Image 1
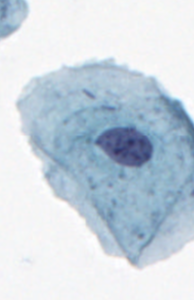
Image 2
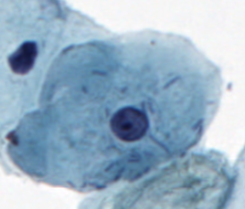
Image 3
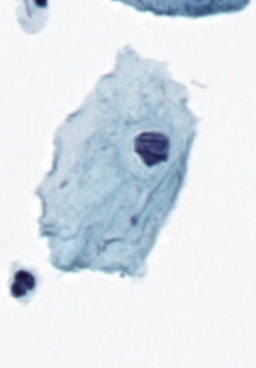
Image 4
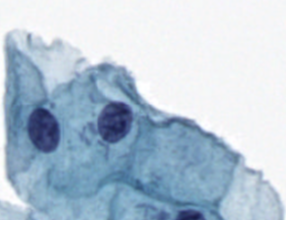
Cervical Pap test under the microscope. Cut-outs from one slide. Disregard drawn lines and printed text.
Image 1: intermediate squamous cell(s)
Image 2: intermediate squamous cell(s)
Image 3: intermediate squamous cell(s)
Image 4: intermediate squamous cell(s)